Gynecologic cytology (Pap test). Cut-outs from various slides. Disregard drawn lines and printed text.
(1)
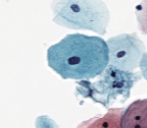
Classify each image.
This shows intermediate squamous cell(s).
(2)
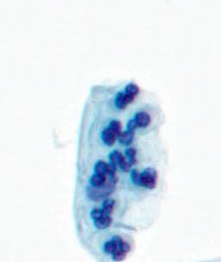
This shows neutrophil(s).
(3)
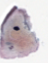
The finding here is superficial squamous cell(s).
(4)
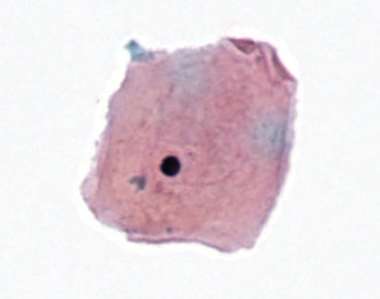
This shows superficial squamous cell(s).
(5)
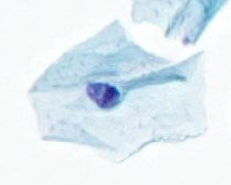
Seen here: atypical squamous cells of undetermined significance (ASC-US) (category: epithelial cell abnormality, squamous).